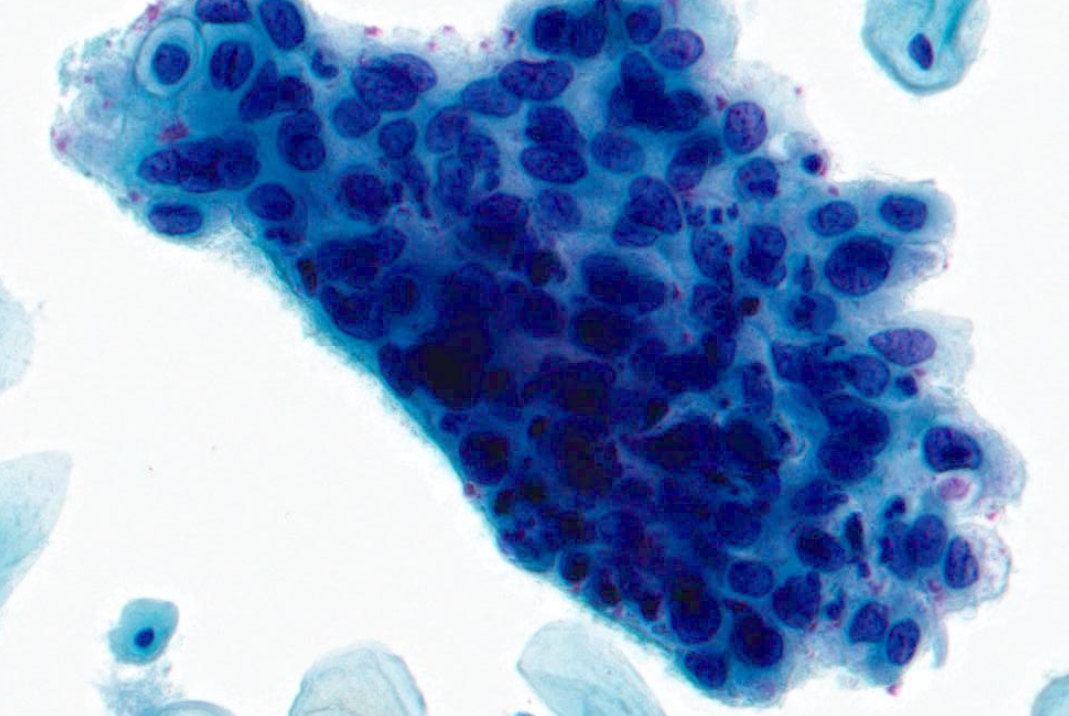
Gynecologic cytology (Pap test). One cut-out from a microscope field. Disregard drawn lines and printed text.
{"finding": "squamous metaplasia", "category": "non-neoplastic finding"}